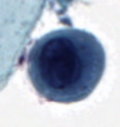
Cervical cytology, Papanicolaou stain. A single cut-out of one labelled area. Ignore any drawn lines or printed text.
The finding here is squamous metaplasia.